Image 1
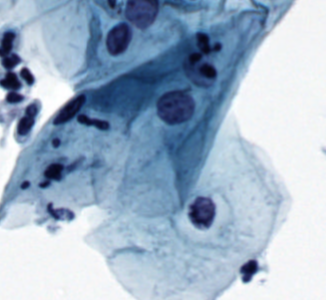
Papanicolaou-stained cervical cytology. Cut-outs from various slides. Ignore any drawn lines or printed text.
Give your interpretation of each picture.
This shows intermediate squamous cell(s).
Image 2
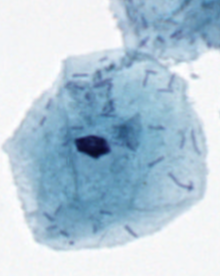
Interpretation: superficial squamous cell(s).
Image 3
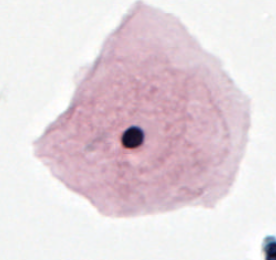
The finding here is superficial squamous cell(s).
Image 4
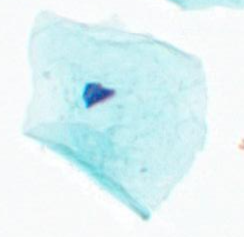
The finding here is superficial squamous cell(s).
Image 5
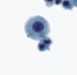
Seen here: squamous metaplasia (category: non-neoplastic finding).
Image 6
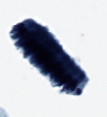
Read as endocervical glandular cell(s).
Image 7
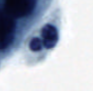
Interpretation: neutrophil(s).
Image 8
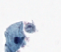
Read as Trichomonas vaginalis.